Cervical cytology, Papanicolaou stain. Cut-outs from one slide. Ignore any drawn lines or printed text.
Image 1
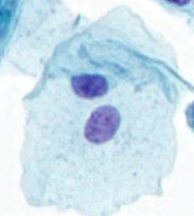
This shows intermediate squamous cell(s).
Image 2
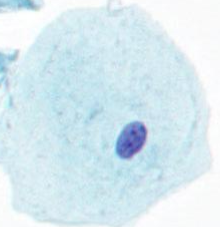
Read as intermediate squamous cell(s).
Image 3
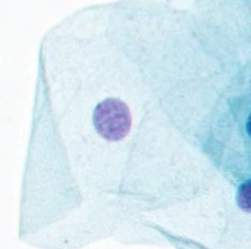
This shows intermediate squamous cell(s).
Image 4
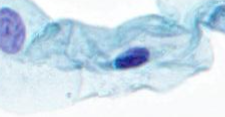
Interpretation: superficial squamous cell(s).
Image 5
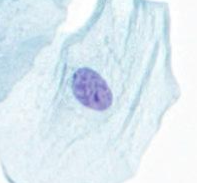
Interpretation: intermediate squamous cell(s).